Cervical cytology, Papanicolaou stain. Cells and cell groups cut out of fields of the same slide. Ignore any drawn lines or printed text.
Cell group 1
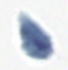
Finding: Trichomonas vaginalis
Category: organism
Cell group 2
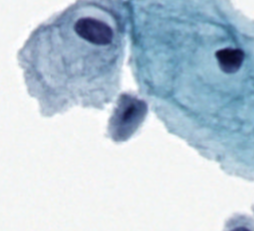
Finding: Trichomonas vaginalis
Category: organism
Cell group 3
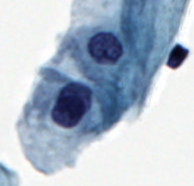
Finding: ASC-US
Category: epithelial cell abnormality, squamous
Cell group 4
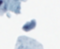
Finding: Trichomonas vaginalis
Category: organism
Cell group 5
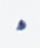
Finding: Trichomonas vaginalis
Category: organism